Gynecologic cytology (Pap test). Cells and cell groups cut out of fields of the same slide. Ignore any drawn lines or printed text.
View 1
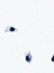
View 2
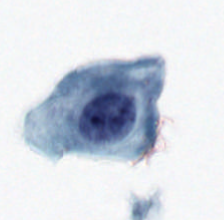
{"view_1": "neutrophil(s)", "view_2": "squamous metaplasia"}